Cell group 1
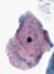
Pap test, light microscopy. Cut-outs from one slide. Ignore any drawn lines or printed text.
This shows superficial squamous cell(s).
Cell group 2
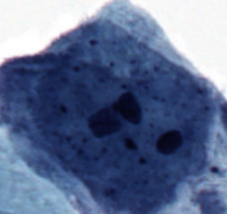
The finding here is superficial squamous cell(s).
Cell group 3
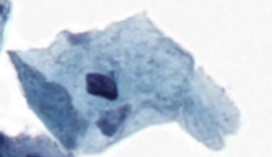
This shows superficial squamous cell(s).